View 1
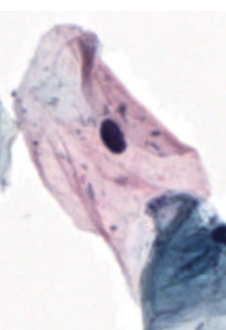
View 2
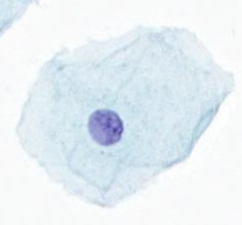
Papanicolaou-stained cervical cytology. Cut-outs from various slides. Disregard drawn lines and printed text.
{"view_1": "superficial squamous cell(s)", "view_2": "intermediate squamous cell(s)"}